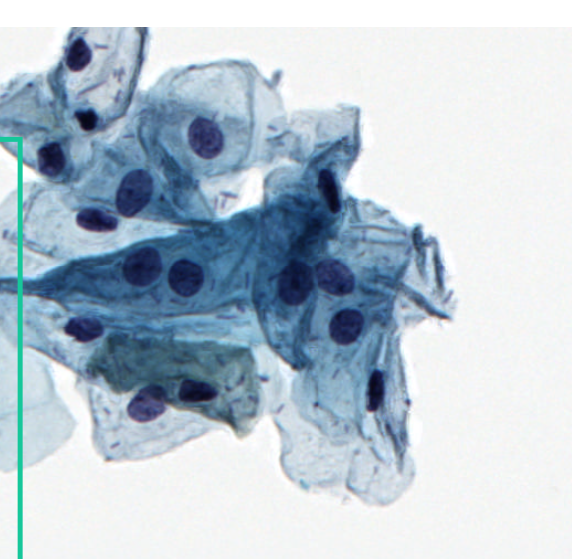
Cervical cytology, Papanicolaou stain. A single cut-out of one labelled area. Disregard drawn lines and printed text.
{"finding": "intermediate squamous cell(s)", "category": "normal cellular component"}